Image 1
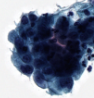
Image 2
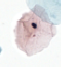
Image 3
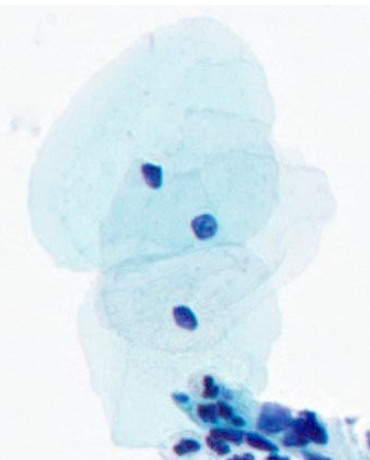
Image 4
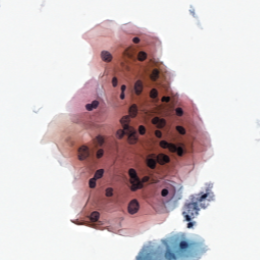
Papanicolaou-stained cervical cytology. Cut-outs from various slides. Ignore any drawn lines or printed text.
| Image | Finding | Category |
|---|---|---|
| 1 | endocervical glandular cell(s) | normal cellular component |
| 2 | superficial squamous cell(s) | normal cellular component |
| 3 | superficial squamous cell(s) | normal cellular component |
| 4 | atypical squamous cells of undetermined significance (ASC-US) | epithelial cell abnormality, squamous |